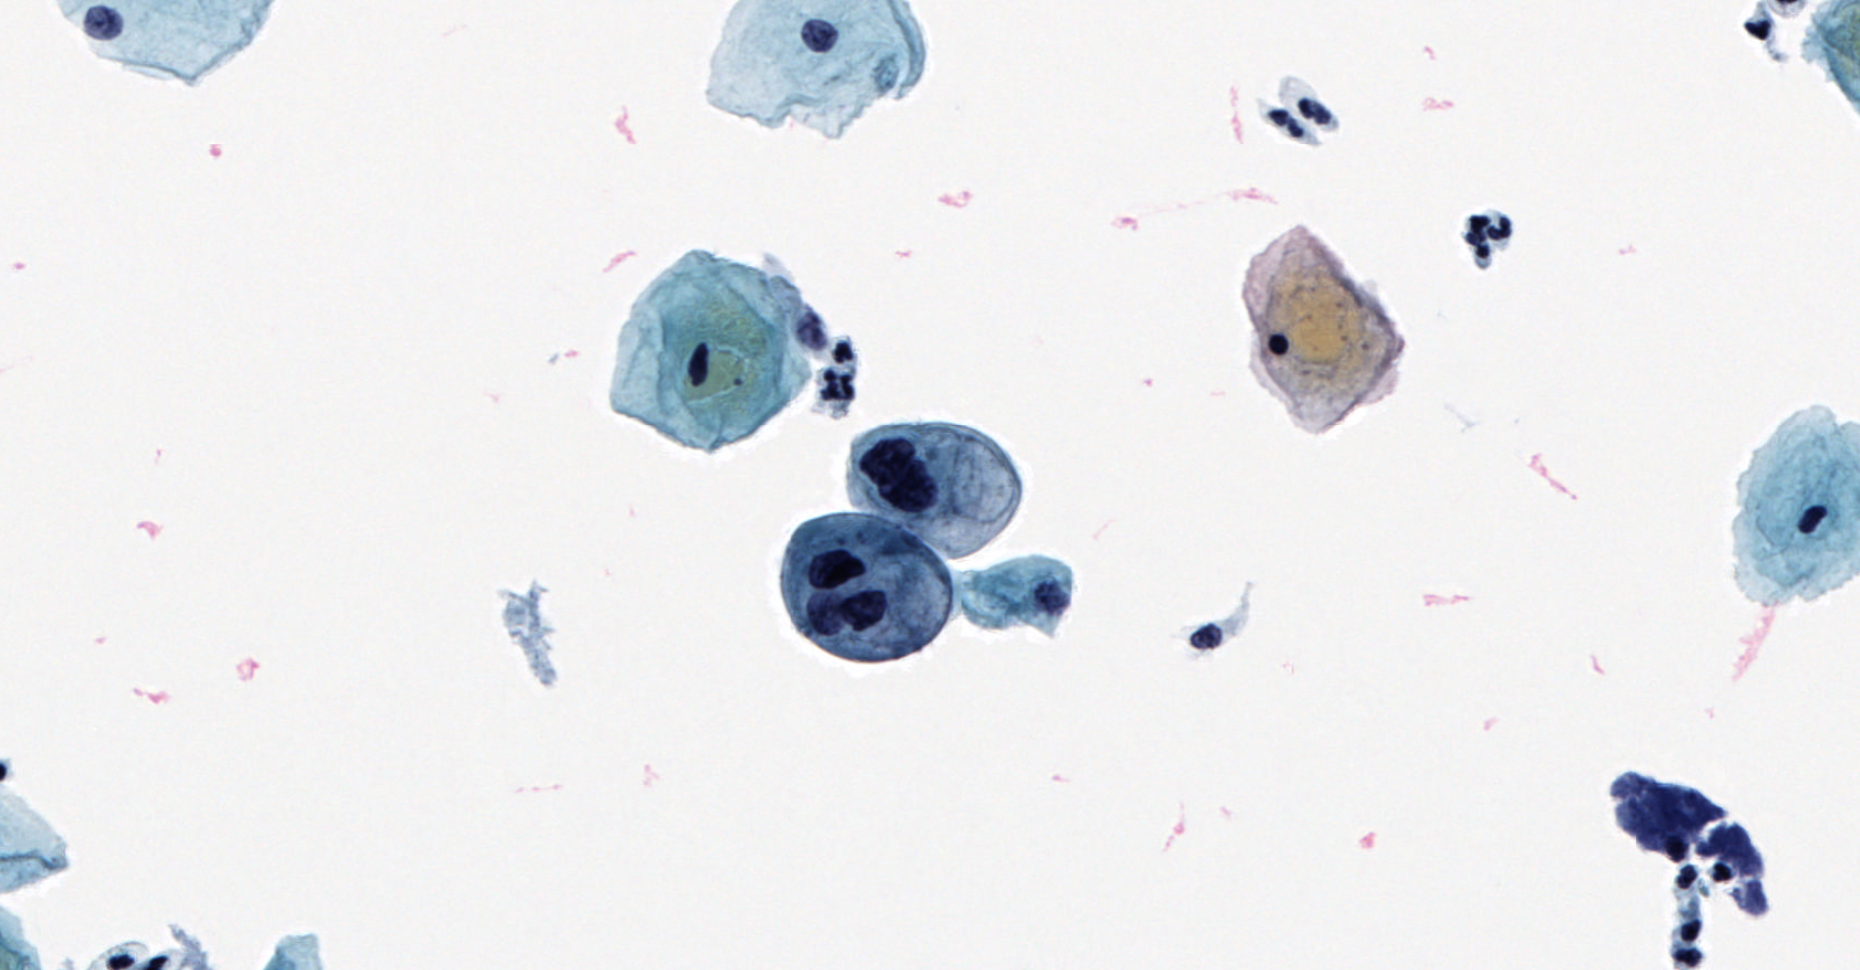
Cervical cytology, Papanicolaou stain.
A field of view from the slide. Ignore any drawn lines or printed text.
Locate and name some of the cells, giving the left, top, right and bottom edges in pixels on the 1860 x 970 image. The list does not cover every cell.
Pregnancy-associated change at left=568, top=252, right=900, bottom=464
HSIL at left=763, top=379, right=1128, bottom=722
Pregnancy-associated change at left=1202, top=202, right=1482, bottom=475
Superficial squamous cell(s) at left=1698, top=392, right=1860, bottom=635